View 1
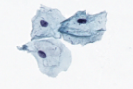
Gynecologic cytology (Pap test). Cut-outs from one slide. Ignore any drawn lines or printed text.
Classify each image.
This shows superficial squamous cell(s).
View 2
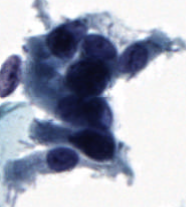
Interpretation: endocervical cell(s).
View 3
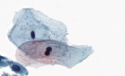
Superficial squamous cell(s). Category: normal cellular component.
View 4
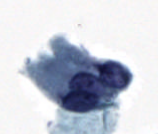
This shows endocervical cell(s).